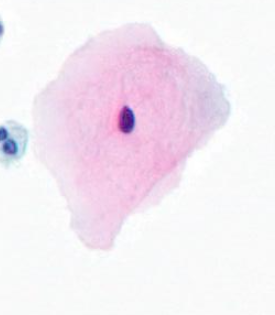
Cervical cytology, Papanicolaou stain.
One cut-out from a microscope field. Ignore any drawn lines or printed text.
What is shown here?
Superficial squamous cell(s).